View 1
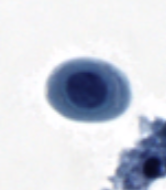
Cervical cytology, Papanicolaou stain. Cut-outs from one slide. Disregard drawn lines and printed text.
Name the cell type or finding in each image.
The finding here is parabasal cell(s).
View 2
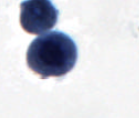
Seen here: basal cell(s) (category: normal cellular component).
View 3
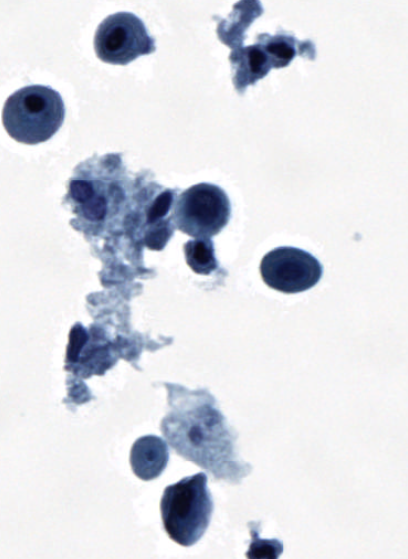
This shows parabasal cell(s).
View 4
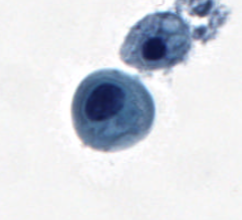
Read as parabasal cell(s).
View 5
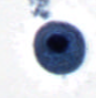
The finding here is basal cell(s).